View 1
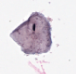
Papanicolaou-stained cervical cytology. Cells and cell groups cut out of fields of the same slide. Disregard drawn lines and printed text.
Read as superficial squamous cell(s).
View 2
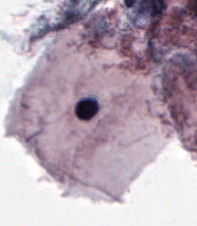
Read as superficial squamous cell(s).
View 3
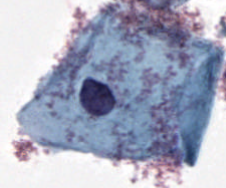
The finding here is intermediate squamous cell(s).
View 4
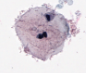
Interpretation: superficial squamous cell(s).
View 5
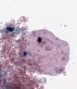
Superficial squamous cell(s). Category: normal cellular component.
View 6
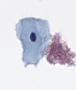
Seen here: intermediate squamous cell(s) (category: normal cellular component).